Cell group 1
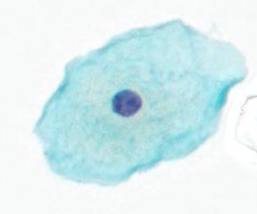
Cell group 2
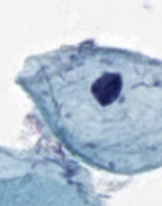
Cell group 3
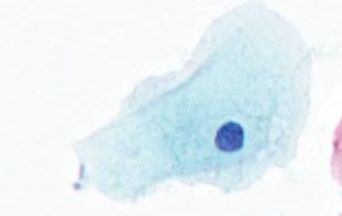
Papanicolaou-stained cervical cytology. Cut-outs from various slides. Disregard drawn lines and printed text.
Cell group 1: intermediate squamous cell(s)
Cell group 2: intermediate squamous cell(s)
Cell group 3: intermediate squamous cell(s)